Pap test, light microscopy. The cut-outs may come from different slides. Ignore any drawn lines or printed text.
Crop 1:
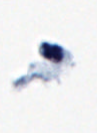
This shows neutrophil(s).
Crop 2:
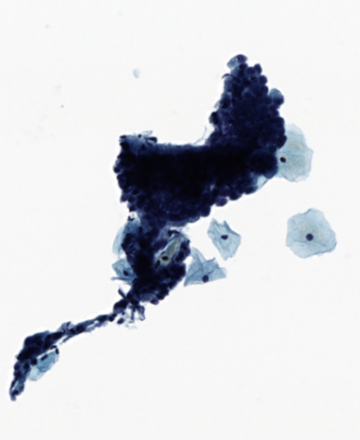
Endocervical glandular cell(s).
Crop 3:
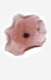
Interpretation: superficial squamous cell(s).
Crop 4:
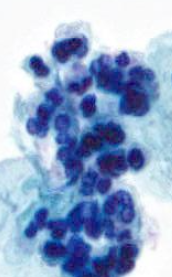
Read as neutrophil(s).
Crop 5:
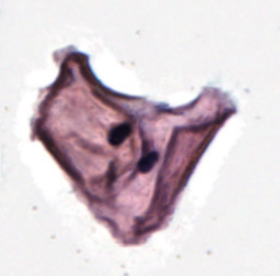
Read as superficial squamous cell(s).
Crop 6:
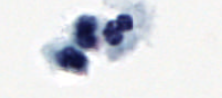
This shows neutrophil(s).
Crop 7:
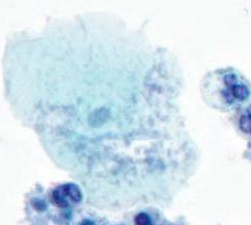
Read as shift in flora suggestive of bacterial vaginosis.
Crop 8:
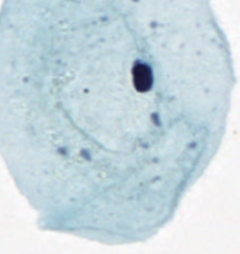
Interpretation: superficial squamous cell(s).